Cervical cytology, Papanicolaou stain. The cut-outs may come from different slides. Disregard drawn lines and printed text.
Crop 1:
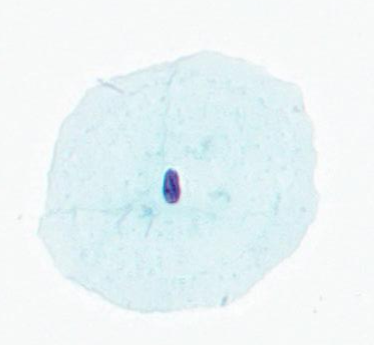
{"finding": "superficial squamous cell(s)", "category": "normal cellular component"}
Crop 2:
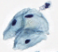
{"finding": "superficial squamous cell(s)", "category": "normal cellular component"}
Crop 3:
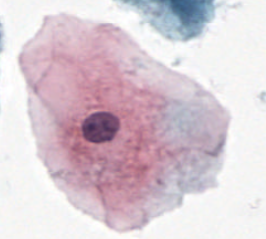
{"finding": "intermediate squamous cell(s)", "category": "normal cellular component"}
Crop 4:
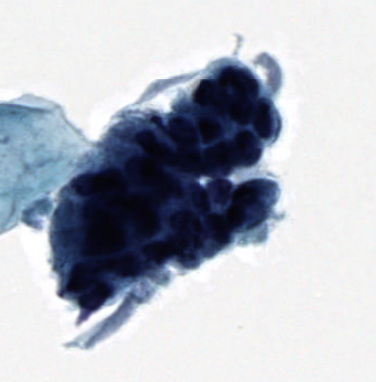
{"finding": "endocervical cell(s)", "category": "normal cellular component"}